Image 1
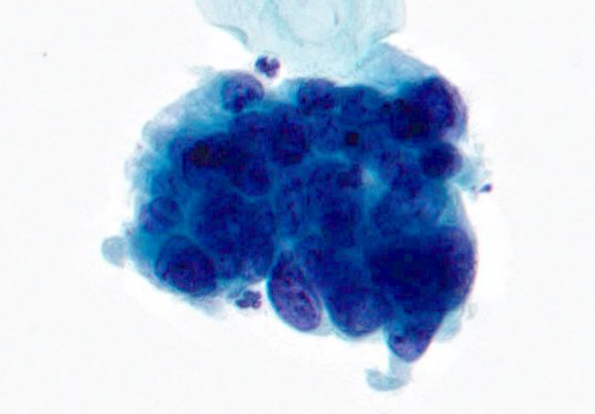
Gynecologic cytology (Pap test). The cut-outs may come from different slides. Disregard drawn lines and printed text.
This shows atypical endocervical cells, not otherwise specified.
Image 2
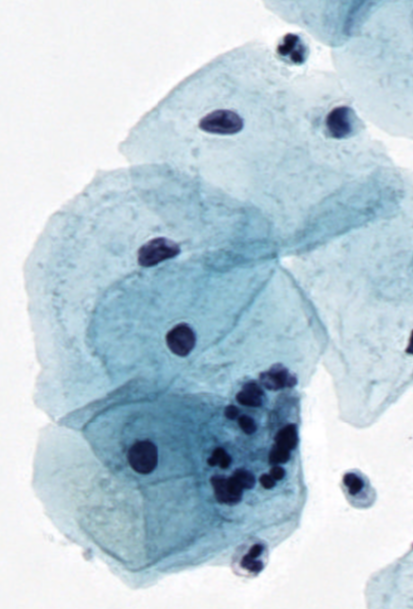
Interpretation: intermediate squamous cell(s).
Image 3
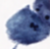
The finding here is Gardnerella vaginalis.
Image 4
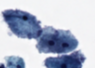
The finding here is Gardnerella vaginalis.
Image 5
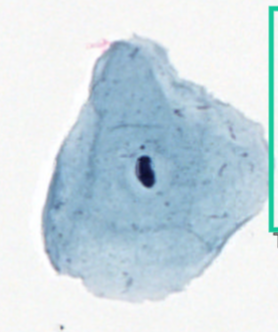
Seen here: superficial squamous cell(s) (category: normal cellular component).
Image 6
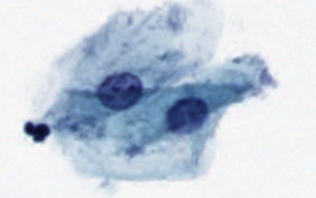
Intermediate squamous cell(s). Category: normal cellular component.